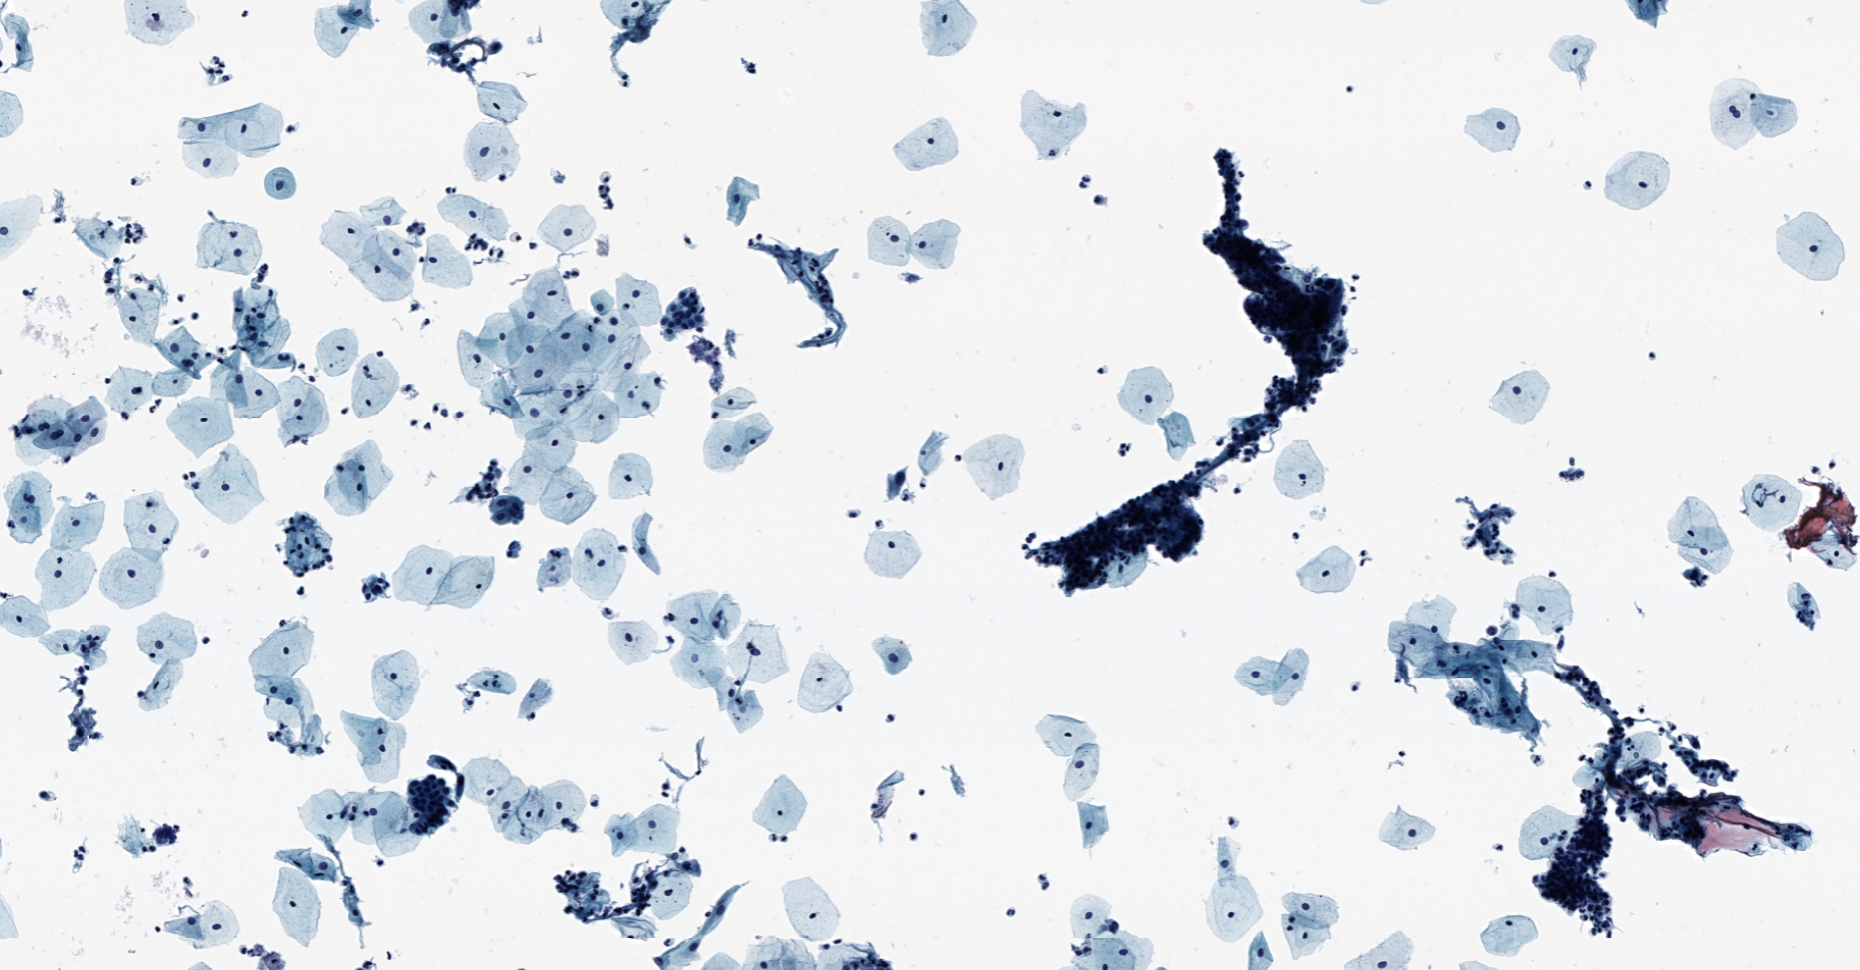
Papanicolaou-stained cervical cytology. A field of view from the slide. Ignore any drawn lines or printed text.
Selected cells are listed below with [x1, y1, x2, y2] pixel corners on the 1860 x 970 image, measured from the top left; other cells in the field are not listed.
1. Polymorphonuclear neutrophil(s): [341, 554, 396, 609]
2. Squamous metaplasia: [647, 280, 716, 347]
3. Polymorphonuclear neutrophil(s): [1546, 440, 1606, 508]